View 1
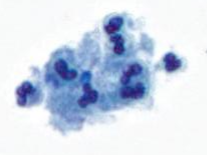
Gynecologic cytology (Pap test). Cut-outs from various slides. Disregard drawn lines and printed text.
Finding: polymorphonuclear neutrophil(s)
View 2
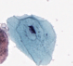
Finding: intermediate squamous cell(s)
Category: normal cellular component
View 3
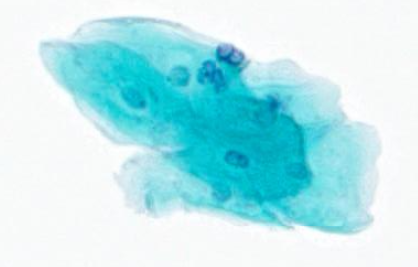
Finding: superficial squamous cell(s)
Category: normal cellular component